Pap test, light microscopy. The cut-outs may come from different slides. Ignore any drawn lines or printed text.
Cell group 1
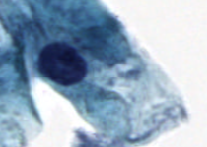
The finding here is atypical squamous cells of undetermined significance (ASC-US).
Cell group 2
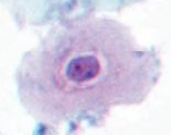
Atypical squamous cells of undetermined significance (ASC-US).
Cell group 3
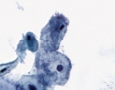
Shift in flora suggestive of bacterial vaginosis. Category: organism.
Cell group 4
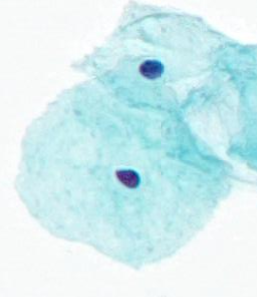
Superficial squamous cell(s).
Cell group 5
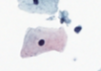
The finding here is superficial squamous cell(s).
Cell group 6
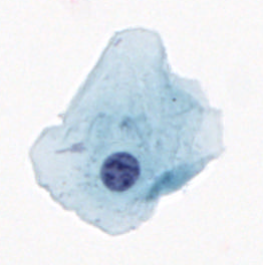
This shows intermediate squamous cell(s).
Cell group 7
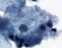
Interpretation: shift in flora suggestive of bacterial vaginosis.
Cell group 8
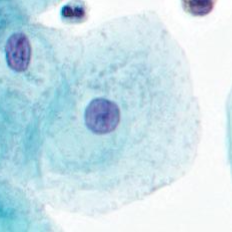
The finding here is intermediate squamous cell(s).